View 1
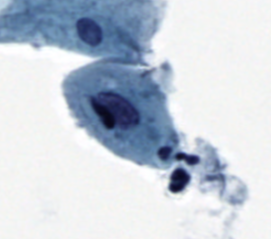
Gynecologic cytology (Pap test).
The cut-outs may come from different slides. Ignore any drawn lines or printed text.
Finding: ASC-US
Category: epithelial cell abnormality, squamous
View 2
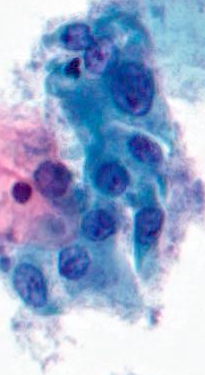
Finding: endocervical glandular cell(s)
Category: normal cellular component
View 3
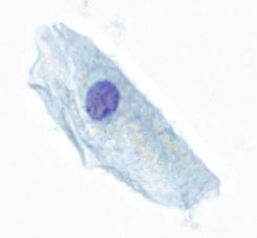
Finding: intermediate squamous cell(s)
Category: normal cellular component
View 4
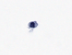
Finding: polymorphonuclear neutrophil(s)
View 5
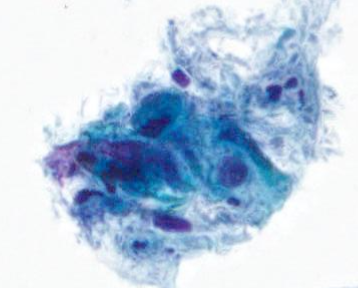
Finding: squamous metaplasia
Category: non-neoplastic finding